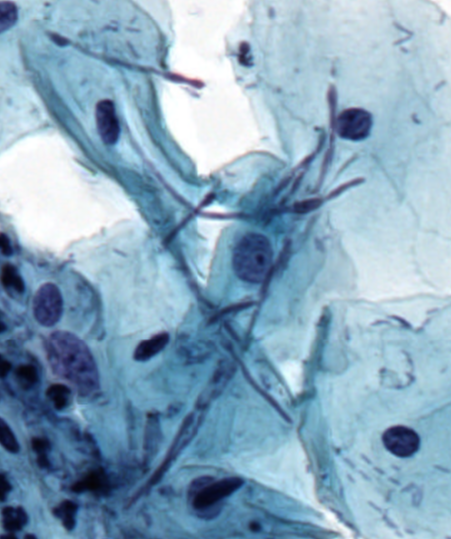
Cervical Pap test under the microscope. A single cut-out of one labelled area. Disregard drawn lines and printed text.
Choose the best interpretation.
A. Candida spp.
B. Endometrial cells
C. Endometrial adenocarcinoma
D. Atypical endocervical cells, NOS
A. Candida spp.